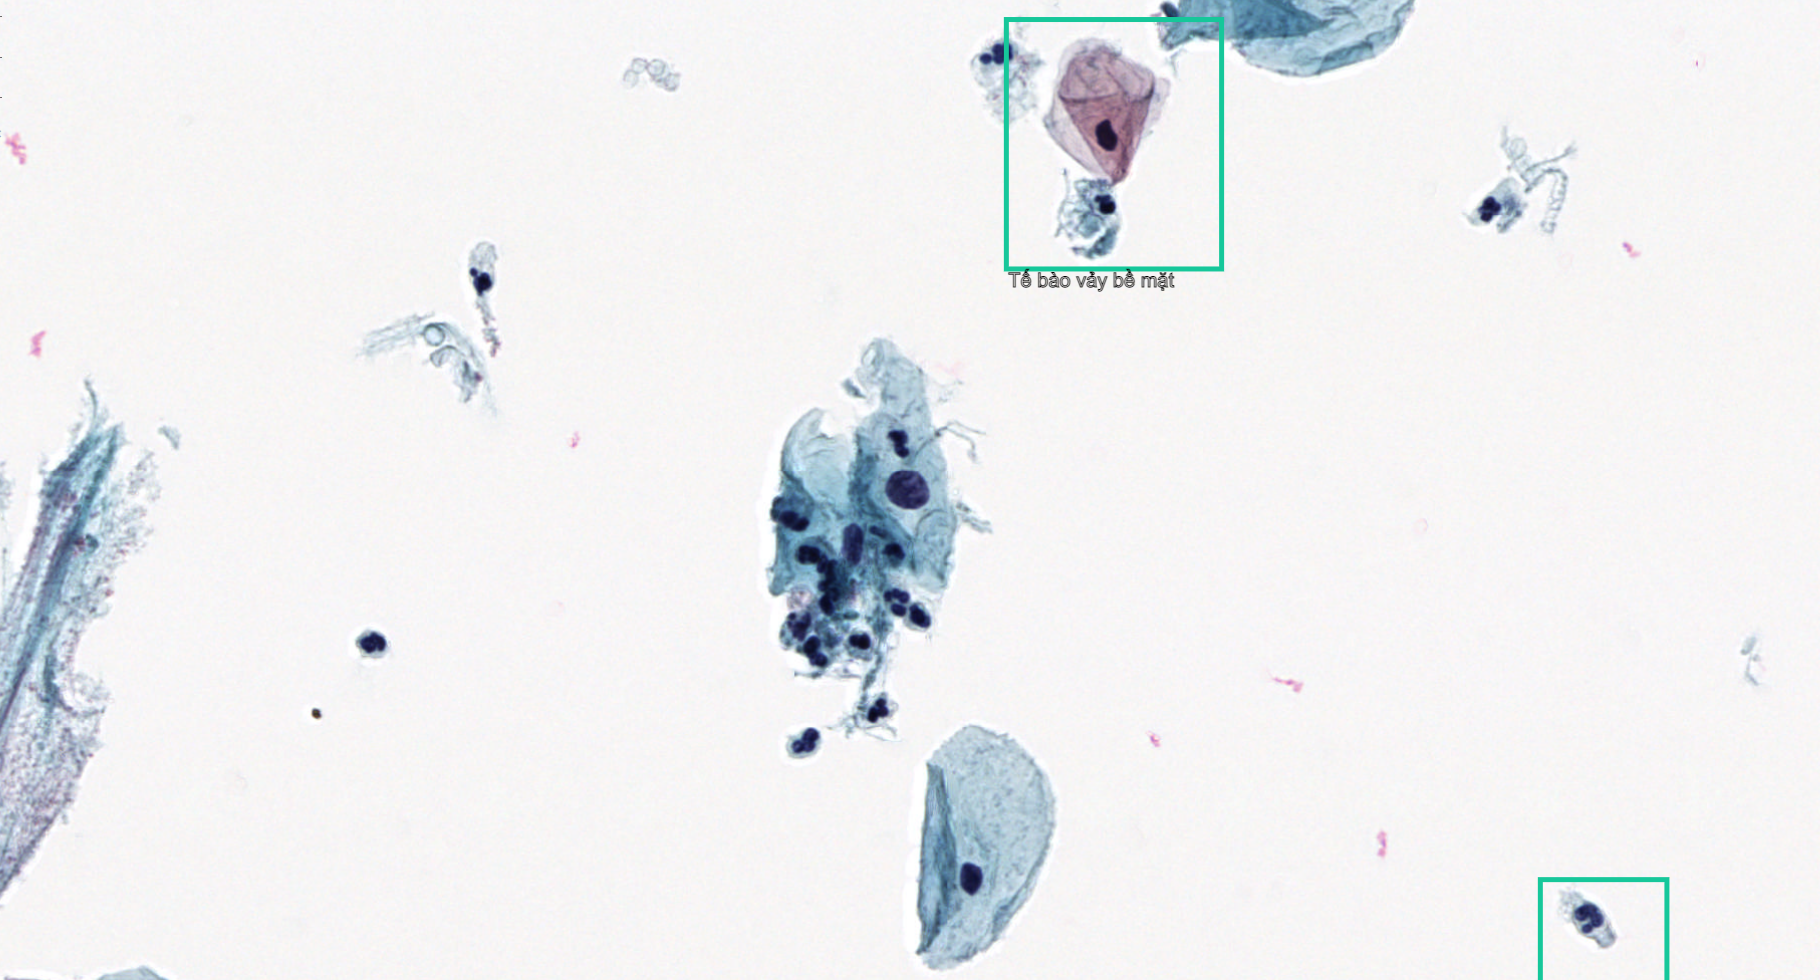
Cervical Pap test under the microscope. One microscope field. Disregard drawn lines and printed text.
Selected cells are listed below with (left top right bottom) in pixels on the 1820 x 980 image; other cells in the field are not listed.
Polymorphonuclear neutrophil(s) at (337 579 462 711)
Polymorphonuclear neutrophil(s) at (434 238 552 349)
Intermediate squamous cell(s) at (754 266 997 601)
Intermediate squamous cell(s) at (883 703 1095 978)
Superficial squamous cell(s) at (1006 20 1222 269)
Polymorphonuclear neutrophil(s) at (1425 143 1568 298)
Polymorphonuclear neutrophil(s) at (1540 880 1667 980)